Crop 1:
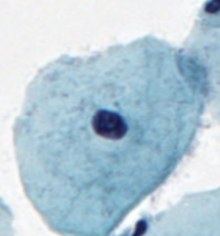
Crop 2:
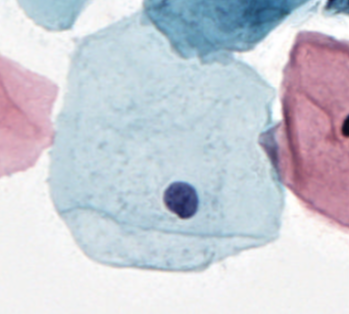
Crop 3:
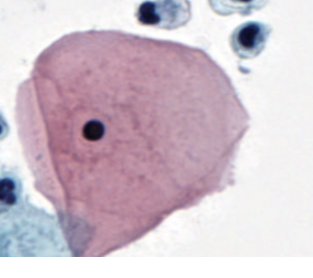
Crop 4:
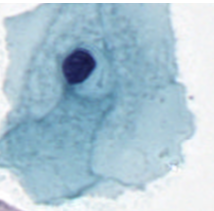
Cervical cytology, Papanicolaou stain.
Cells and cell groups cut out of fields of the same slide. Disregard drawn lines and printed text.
Crop 1: intermediate squamous cell(s)
Crop 2: intermediate squamous cell(s)
Crop 3: superficial squamous cell(s)
Crop 4: intermediate squamous cell(s)